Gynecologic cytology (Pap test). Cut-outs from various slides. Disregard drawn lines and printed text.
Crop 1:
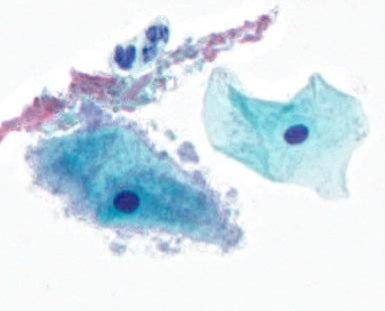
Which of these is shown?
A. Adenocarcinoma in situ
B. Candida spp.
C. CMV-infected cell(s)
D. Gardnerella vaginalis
D. Gardnerella vaginalis
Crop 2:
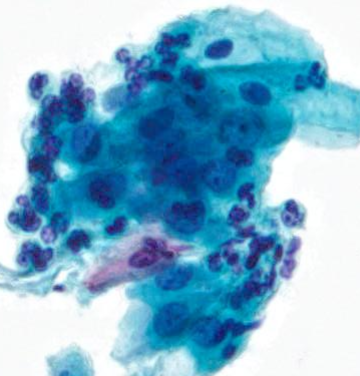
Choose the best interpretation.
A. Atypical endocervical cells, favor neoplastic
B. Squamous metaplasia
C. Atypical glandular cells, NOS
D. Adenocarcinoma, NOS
B. Squamous metaplasia
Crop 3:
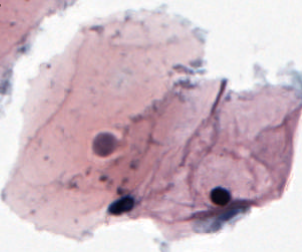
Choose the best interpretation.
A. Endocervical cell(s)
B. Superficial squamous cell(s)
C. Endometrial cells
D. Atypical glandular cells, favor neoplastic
B. Superficial squamous cell(s)